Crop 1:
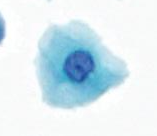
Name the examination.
Cervical cytology, Papanicolaou stain.
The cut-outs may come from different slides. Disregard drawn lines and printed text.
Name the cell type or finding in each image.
Intermediate squamous cell(s).
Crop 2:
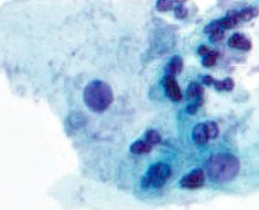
Seen here: shift in flora suggestive of bacterial vaginosis (category: organism).
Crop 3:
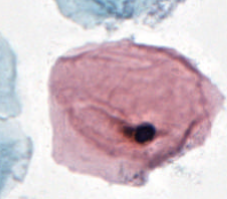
Read as superficial squamous cell(s).
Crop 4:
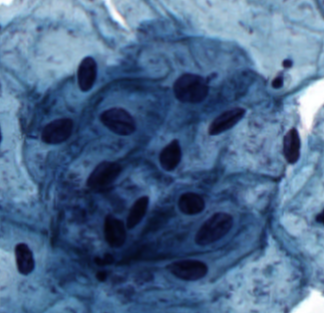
Interpretation: pregnancy-associated change.
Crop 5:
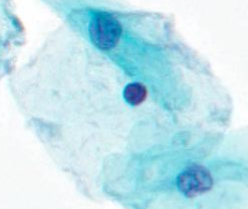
Low-grade squamous intraepithelial lesion (LSIL). Category: epithelial cell abnormality, squamous.
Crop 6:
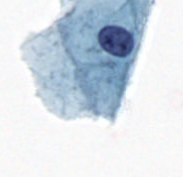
Intermediate squamous cell(s). Category: normal cellular component.
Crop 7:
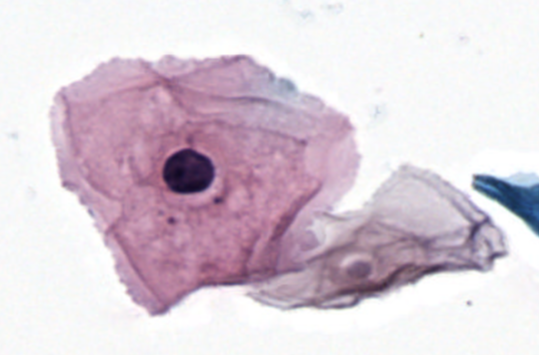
Superficial squamous cell(s). Category: normal cellular component.
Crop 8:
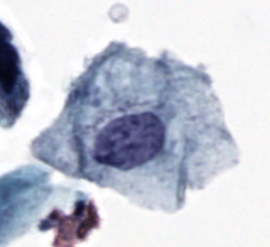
ASC-US. Category: epithelial cell abnormality, squamous.